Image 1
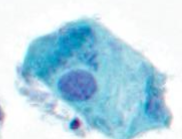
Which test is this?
Cervical cytology, Papanicolaou stain.
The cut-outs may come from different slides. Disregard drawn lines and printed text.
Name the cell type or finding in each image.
Intermediate squamous cell(s). Category: normal cellular component.
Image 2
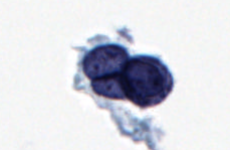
Read as high-grade squamous intraepithelial lesion (HSIL).
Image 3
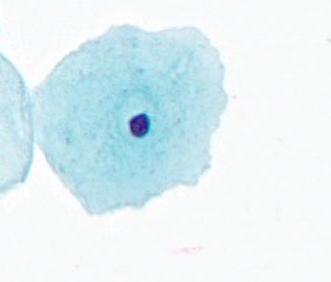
Interpretation: superficial squamous cell(s).
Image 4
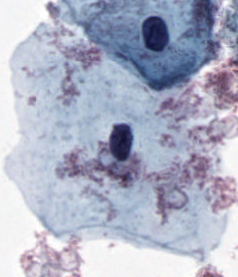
Read as intermediate squamous cell(s).
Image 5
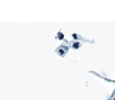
The finding here is polymorphonuclear neutrophil(s).
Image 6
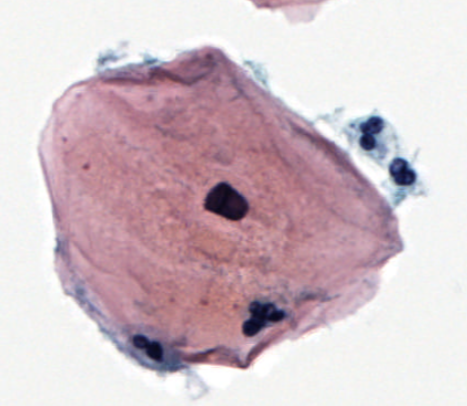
The finding here is superficial squamous cell(s).